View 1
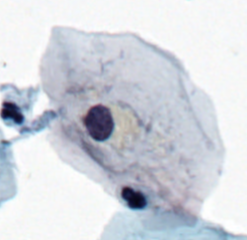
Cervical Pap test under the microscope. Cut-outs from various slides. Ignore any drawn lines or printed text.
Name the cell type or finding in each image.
Interpretation: superficial squamous cell(s).
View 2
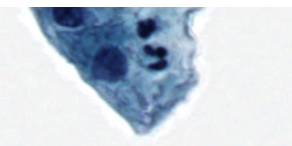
This shows intermediate squamous cell(s).
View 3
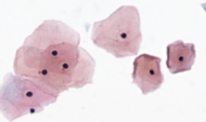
Interpretation: superficial squamous cell(s).
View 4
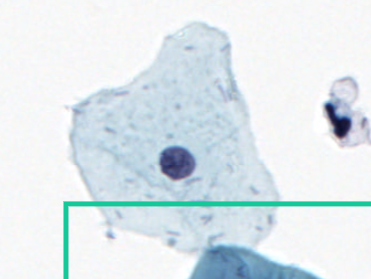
Interpretation: intermediate squamous cell(s).
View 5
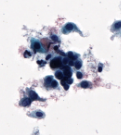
The finding here is squamous metaplasia.
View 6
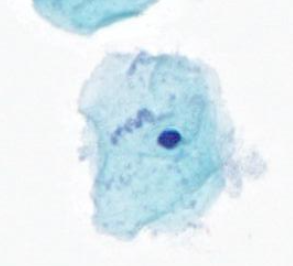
This shows superficial squamous cell(s).